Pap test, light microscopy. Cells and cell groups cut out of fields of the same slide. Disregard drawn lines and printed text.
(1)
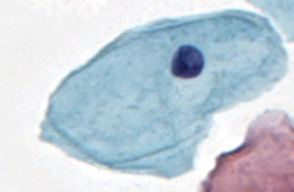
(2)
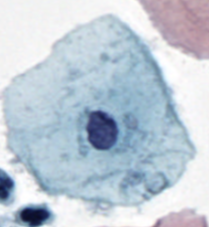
Image 1: intermediate squamous cell(s)
Image 2: intermediate squamous cell(s)